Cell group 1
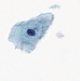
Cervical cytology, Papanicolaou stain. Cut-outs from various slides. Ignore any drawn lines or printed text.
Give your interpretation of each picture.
Read as intermediate squamous cell(s).
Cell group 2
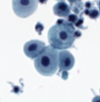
This shows squamous metaplasia.
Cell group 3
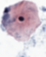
The finding here is superficial squamous cell(s).
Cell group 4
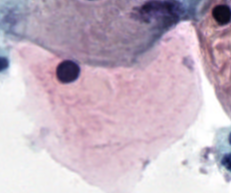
This shows superficial squamous cell(s).
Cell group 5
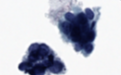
Read as endometrial cells.